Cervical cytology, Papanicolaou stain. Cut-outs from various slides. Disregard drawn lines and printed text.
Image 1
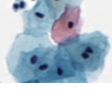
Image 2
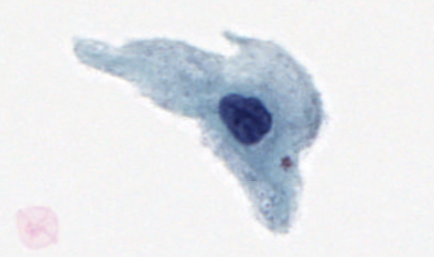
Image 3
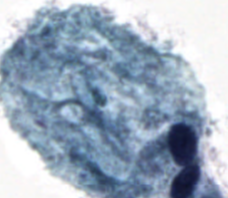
Image 1: intermediate squamous cell(s)
Image 2: intermediate squamous cell(s)
Image 3: superficial squamous cell(s)